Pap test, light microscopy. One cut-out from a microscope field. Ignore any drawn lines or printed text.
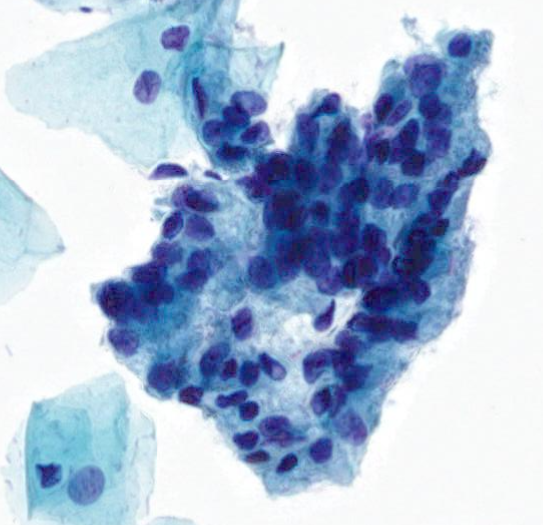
Finding: endocervical cell(s)
Category: normal cellular component